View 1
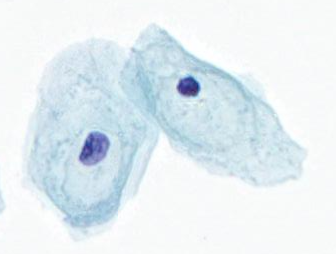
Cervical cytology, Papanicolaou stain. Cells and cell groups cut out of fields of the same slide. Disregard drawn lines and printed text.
The finding here is intermediate squamous cell(s).
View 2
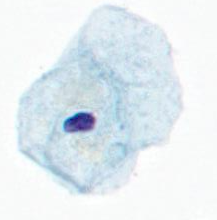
Seen here: intermediate squamous cell(s) (category: normal cellular component).
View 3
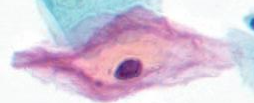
Read as atypical squamous cells of undetermined significance (ASC-US).
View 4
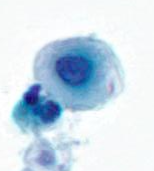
The finding here is parabasal cell(s).
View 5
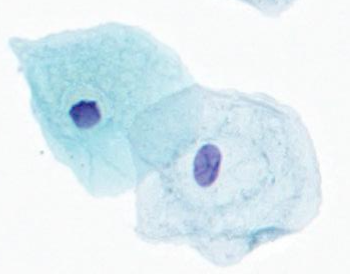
Interpretation: intermediate squamous cell(s).